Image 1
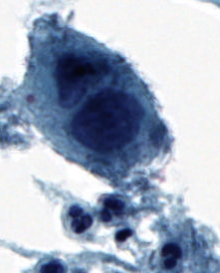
Papanicolaou-stained cervical cytology.
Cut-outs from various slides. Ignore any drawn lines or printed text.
High-grade squamous intraepithelial lesion (HSIL). Category: epithelial cell abnormality, squamous.
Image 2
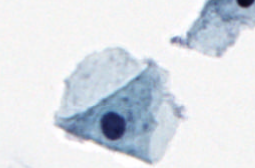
Seen here: intermediate squamous cell(s) (category: normal cellular component).
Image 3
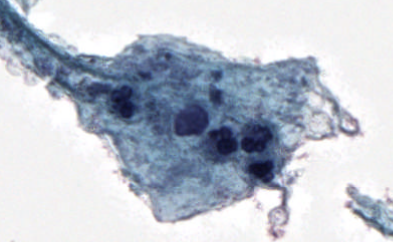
Interpretation: intermediate squamous cell(s).
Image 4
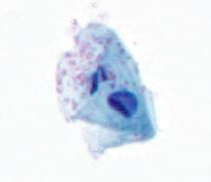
This shows intermediate squamous cell(s).
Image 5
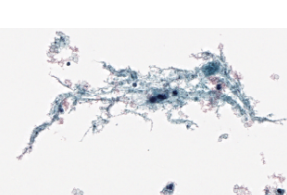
Candida spp. Category: organism.